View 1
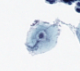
Cervical cytology, Papanicolaou stain.
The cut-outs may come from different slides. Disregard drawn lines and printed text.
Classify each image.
Squamous cell(s) with a perinuclear halo.
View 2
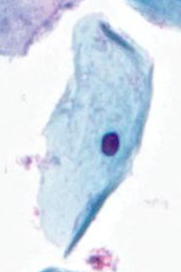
Read as superficial squamous cell(s).
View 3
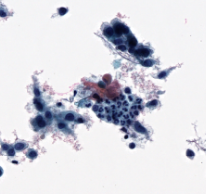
ASC-H.
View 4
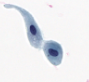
Read as squamous metaplasia.
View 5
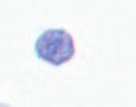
Lymphocyte(s).
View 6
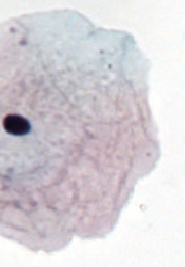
This shows keratotic change.